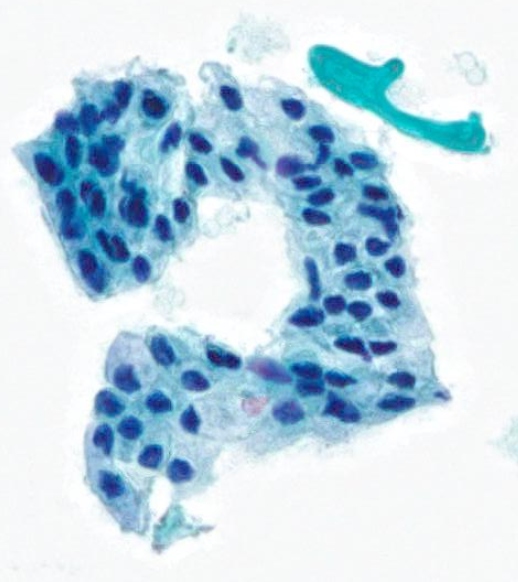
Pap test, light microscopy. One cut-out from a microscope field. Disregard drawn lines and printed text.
Finding: squamous metaplasia
Category: non-neoplastic finding